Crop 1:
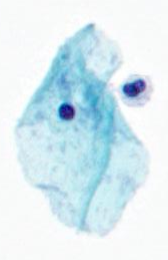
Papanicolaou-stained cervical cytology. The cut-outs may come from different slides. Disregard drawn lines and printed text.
Intermediate squamous cell(s). Category: normal cellular component.
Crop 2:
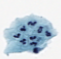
The finding here is polymorphonuclear neutrophil(s).
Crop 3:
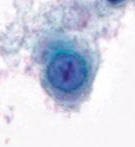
Seen here: high-grade squamous intraepithelial lesion (HSIL) (category: epithelial cell abnormality, squamous).
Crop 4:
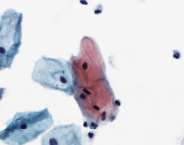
This shows keratotic change.
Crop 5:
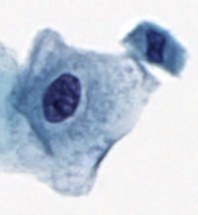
Seen here: intermediate squamous cell(s) (category: normal cellular component).